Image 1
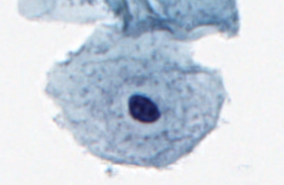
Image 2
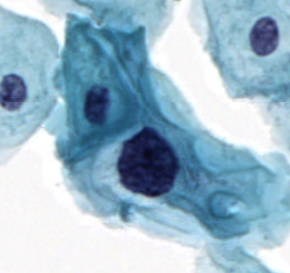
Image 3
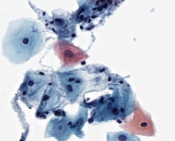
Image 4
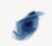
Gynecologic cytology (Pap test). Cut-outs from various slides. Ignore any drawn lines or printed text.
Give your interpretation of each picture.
Image 1: superficial squamous cell(s)
Image 2: LSIL
Image 3: Candida spp.
Image 4: squamous metaplasia